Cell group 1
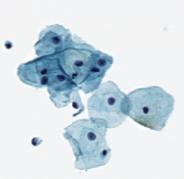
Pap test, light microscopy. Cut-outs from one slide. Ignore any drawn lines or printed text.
Read as intermediate squamous cell(s).
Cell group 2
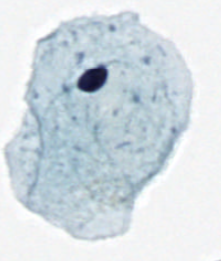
The finding here is intermediate squamous cell(s).
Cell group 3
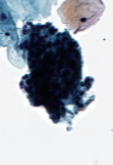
The finding here is neutrophil(s).
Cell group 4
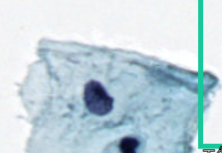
The finding here is intermediate squamous cell(s).
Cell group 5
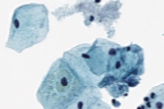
Intermediate squamous cell(s). Category: normal cellular component.
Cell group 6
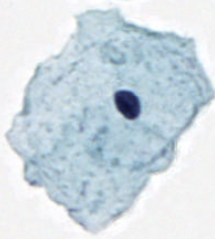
Read as intermediate squamous cell(s).
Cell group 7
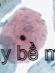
Superficial squamous cell(s). Category: normal cellular component.
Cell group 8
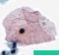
The finding here is superficial squamous cell(s).